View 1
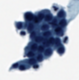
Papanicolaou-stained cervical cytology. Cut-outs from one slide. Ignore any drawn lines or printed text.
Parabasal cell(s).
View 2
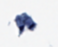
Endocervical glandular cell(s).
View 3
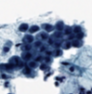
Read as endocervical glandular cell(s).
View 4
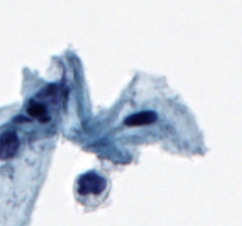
Interpretation: superficial squamous cell(s).
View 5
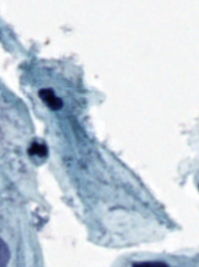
Read as superficial squamous cell(s).
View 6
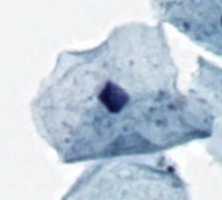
Superficial squamous cell(s). Category: normal cellular component.
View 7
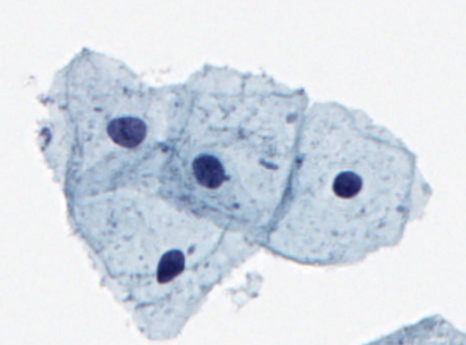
Read as superficial squamous cell(s).
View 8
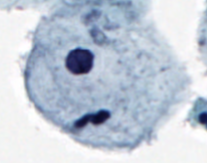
Read as superficial squamous cell(s).